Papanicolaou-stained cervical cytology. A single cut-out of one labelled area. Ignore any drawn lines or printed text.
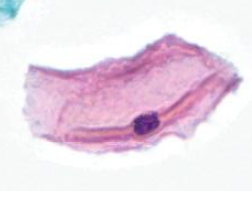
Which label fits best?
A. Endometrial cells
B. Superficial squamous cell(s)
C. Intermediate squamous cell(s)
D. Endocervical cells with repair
B. Superficial squamous cell(s)